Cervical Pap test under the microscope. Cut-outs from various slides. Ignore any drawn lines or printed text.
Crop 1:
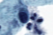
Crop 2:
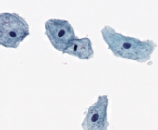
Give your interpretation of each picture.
Crop 1: atypical squamous cells, cannot exclude HSIL (ASC-H)
Crop 2: intermediate squamous cell(s)